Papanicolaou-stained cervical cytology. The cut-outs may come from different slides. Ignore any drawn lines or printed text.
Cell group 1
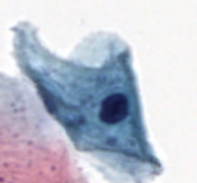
This shows intermediate squamous cell(s).
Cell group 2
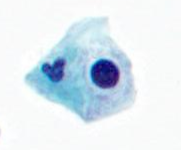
ASC-US.
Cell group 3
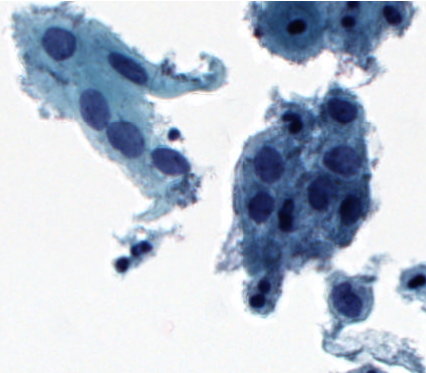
Seen here: squamous metaplasia (category: non-neoplastic finding).
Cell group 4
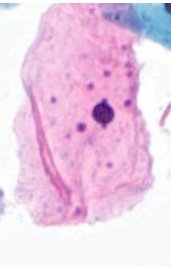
Superficial squamous cell(s). Category: normal cellular component.
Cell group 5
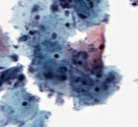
Shift in flora suggestive of bacterial vaginosis.
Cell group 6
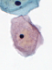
Read as superficial squamous cell(s).
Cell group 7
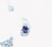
This shows polymorphonuclear neutrophil(s).
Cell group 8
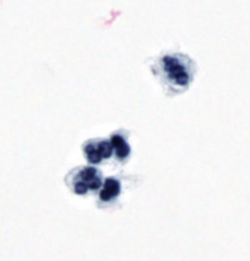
The finding here is polymorphonuclear neutrophil(s).